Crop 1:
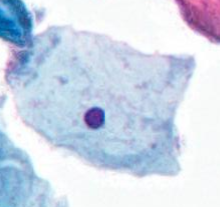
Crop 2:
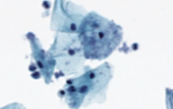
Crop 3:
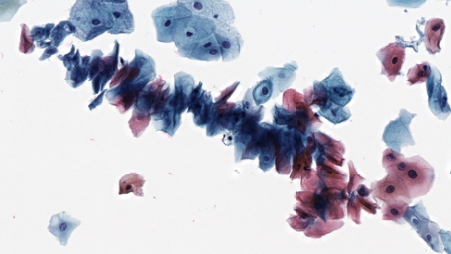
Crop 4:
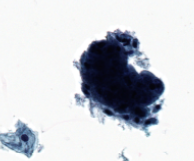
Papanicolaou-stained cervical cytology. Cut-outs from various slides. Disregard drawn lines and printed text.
Crop 1: superficial squamous cell(s)
Crop 2: Gardnerella vaginalis (shift in flora suggestive of bacterial vaginosis)
Crop 3: Candida spp.
Crop 4: atypical glandular cells, favor neoplastic (AGC-FN)